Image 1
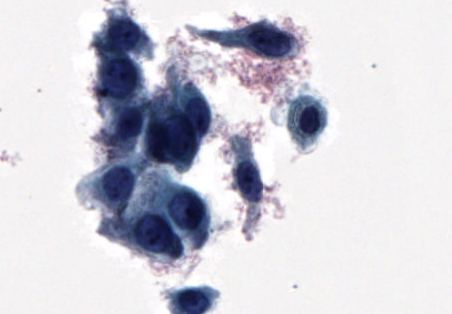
Cervical cytology, Papanicolaou stain.
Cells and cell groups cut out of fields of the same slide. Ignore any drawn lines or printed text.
Read as high-grade squamous intraepithelial lesion (HSIL).
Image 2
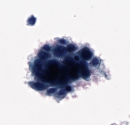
Interpretation: squamous cell carcinoma (SCC).
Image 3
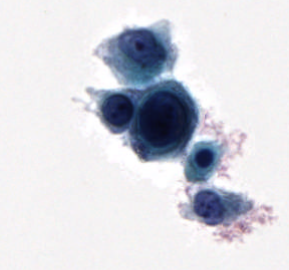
High-grade squamous intraepithelial lesion (HSIL). Category: epithelial cell abnormality, squamous.